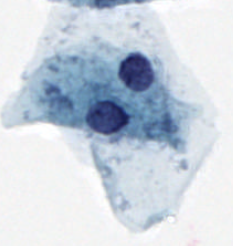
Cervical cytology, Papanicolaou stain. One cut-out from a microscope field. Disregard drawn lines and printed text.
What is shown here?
Intermediate squamous cell(s). Category: normal cellular component.